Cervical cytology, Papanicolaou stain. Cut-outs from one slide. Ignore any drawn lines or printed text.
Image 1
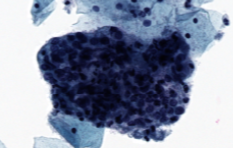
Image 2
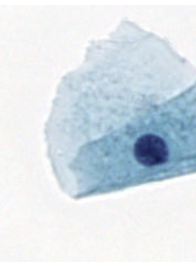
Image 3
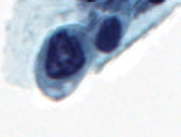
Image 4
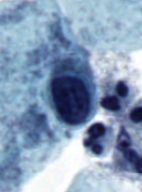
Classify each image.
Image 1: endocervical cell(s)
Image 2: intermediate squamous cell(s)
Image 3: ASC-H
Image 4: ASC-H